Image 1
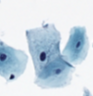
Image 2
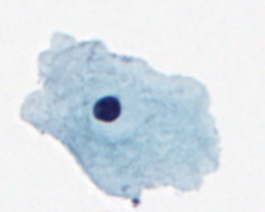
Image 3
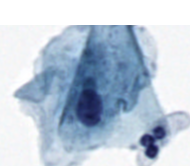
Cervical cytology, Papanicolaou stain.
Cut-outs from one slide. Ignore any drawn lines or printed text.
Image 1: intermediate squamous cell(s)
Image 2: intermediate squamous cell(s)
Image 3: intermediate squamous cell(s)